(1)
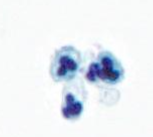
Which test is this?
Cervical Pap test under the microscope.
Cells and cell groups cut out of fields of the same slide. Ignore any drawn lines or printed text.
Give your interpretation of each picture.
This shows polymorphonuclear neutrophil(s).
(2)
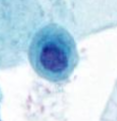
The finding here is parabasal cell(s).
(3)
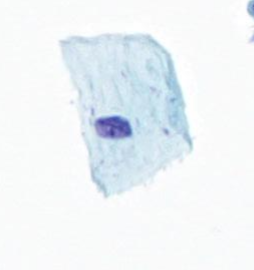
The finding here is intermediate squamous cell(s).
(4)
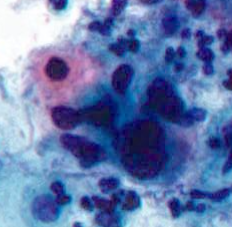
Seen here: HSIL (category: epithelial cell abnormality, squamous).
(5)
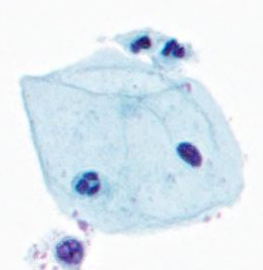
The finding here is intermediate squamous cell(s).